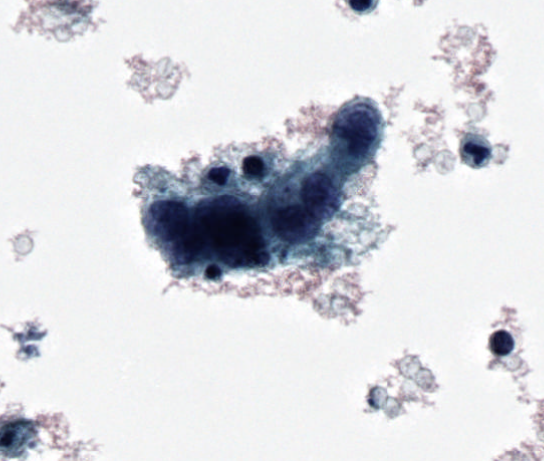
Gynecologic cytology (Pap test).
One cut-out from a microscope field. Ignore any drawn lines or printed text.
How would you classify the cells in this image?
Read as atypical glandular cells, NOS.